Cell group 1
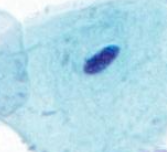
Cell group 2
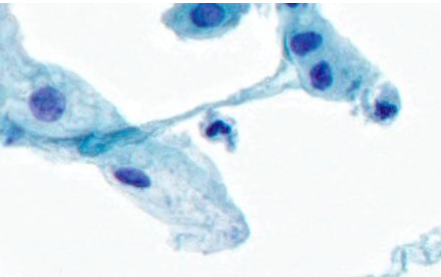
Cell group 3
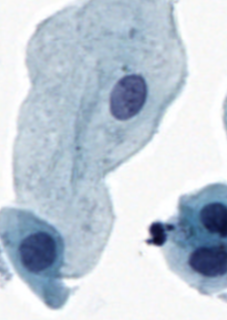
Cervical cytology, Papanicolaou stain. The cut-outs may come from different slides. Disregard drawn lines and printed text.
Cell group 1: superficial squamous cell(s)
Cell group 2: parabasal cell(s)
Cell group 3: intermediate squamous cell(s)